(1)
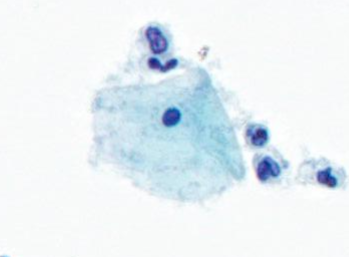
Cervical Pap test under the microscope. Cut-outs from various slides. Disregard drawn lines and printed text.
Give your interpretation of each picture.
The finding here is superficial squamous cell(s).
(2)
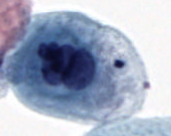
Read as LSIL.
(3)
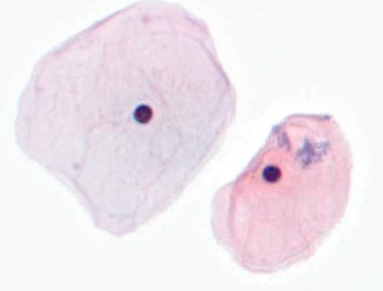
Seen here: superficial squamous cell(s) (category: normal cellular component).
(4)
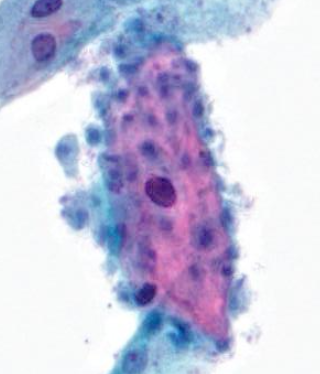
Trichomonas vaginalis. Category: organism.